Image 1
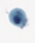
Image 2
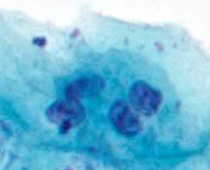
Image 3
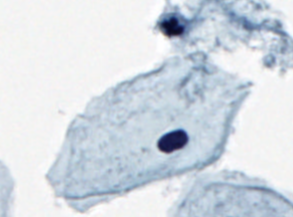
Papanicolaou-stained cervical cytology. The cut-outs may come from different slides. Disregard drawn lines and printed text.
Image 1: parabasal cell(s)
Image 2: ASC-US
Image 3: superficial squamous cell(s)